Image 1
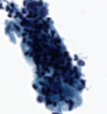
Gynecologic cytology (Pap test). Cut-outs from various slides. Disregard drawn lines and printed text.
Finding: neutrophil(s)
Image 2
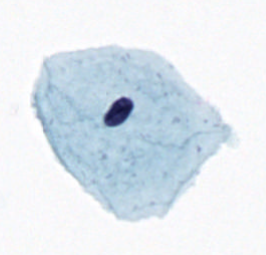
Finding: intermediate squamous cell(s)
Category: normal cellular component
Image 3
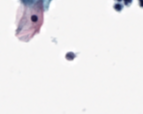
Finding: Trichomonas vaginalis
Category: organism
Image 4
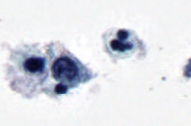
Finding: neutrophil(s)